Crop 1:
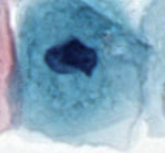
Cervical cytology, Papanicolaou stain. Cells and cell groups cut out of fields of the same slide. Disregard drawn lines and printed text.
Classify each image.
Interpretation: intermediate squamous cell(s).
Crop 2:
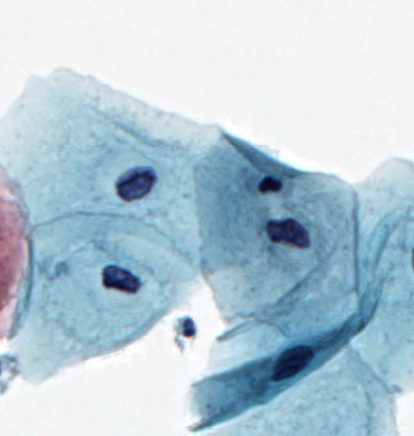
Seen here: intermediate squamous cell(s) (category: normal cellular component).
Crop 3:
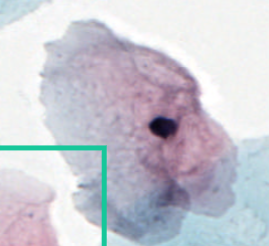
Seen here: superficial squamous cell(s) (category: normal cellular component).
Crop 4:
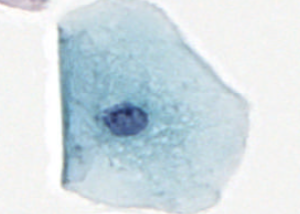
Seen here: intermediate squamous cell(s) (category: normal cellular component).